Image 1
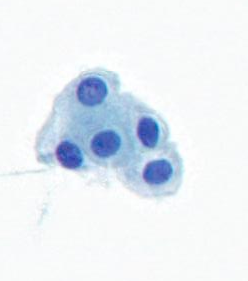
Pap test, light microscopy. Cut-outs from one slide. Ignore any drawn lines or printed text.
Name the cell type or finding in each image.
Squamous metaplasia. Category: non-neoplastic finding.
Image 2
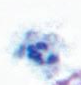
Interpretation: neutrophil(s).
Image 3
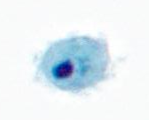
Parabasal cell(s). Category: normal cellular component.